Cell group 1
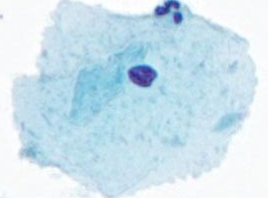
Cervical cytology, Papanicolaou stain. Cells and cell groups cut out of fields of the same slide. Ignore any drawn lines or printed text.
{"finding": "superficial squamous cell(s)", "category": "normal cellular component"}
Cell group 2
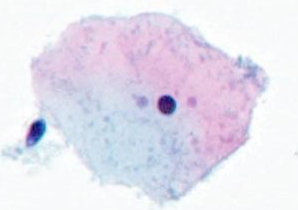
{"finding": "superficial squamous cell(s)", "category": "normal cellular component"}
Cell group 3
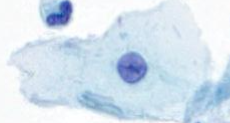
{"finding": "intermediate squamous cell(s)", "category": "normal cellular component"}
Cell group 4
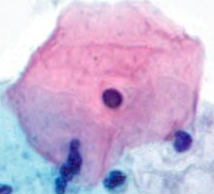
{"finding": "superficial squamous cell(s)", "category": "normal cellular component"}
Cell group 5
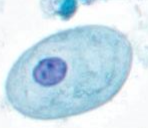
{"finding": "ASC-H", "category": "epithelial cell abnormality, squamous"}